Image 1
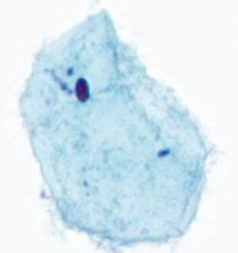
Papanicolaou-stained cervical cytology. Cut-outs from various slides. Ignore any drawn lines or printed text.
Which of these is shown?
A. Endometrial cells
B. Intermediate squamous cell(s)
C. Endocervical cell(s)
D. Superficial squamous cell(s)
D. Superficial squamous cell(s)
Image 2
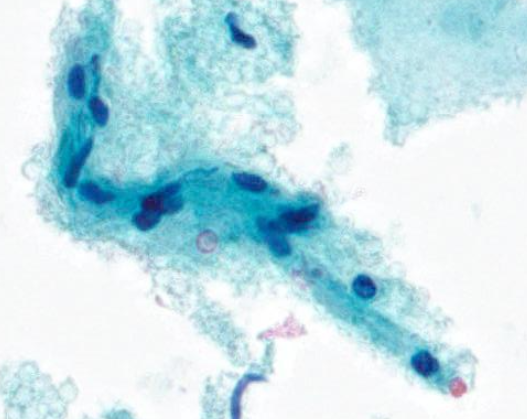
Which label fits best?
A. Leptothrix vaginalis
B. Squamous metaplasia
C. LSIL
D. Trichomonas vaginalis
B. Squamous metaplasia